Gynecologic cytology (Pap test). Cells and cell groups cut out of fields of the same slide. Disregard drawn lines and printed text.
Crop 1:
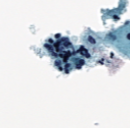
Interpretation: polymorphonuclear neutrophil(s).
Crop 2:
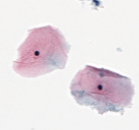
Superficial squamous cell(s). Category: normal cellular component.
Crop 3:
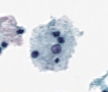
Seen here: intermediate squamous cell(s) (category: normal cellular component).
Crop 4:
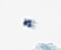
Read as polymorphonuclear neutrophil(s).
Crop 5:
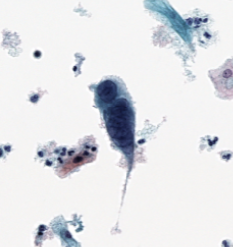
The finding here is cell(s) infected with herpes simplex virus (HSV).